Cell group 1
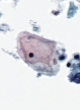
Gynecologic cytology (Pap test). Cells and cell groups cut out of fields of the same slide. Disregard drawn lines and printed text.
Seen here: superficial squamous cell(s) (category: normal cellular component).
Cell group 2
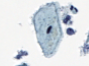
Superficial squamous cell(s). Category: normal cellular component.
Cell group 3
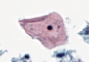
Read as superficial squamous cell(s).
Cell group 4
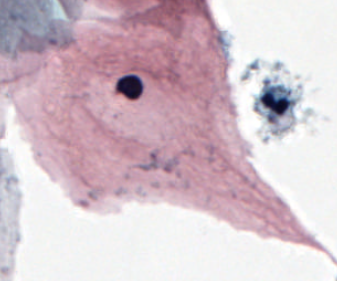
Superficial squamous cell(s). Category: normal cellular component.
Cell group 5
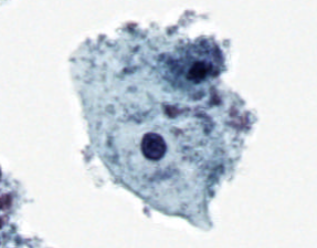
This shows intermediate squamous cell(s).